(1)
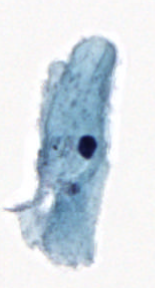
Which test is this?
Cervical Pap test under the microscope.
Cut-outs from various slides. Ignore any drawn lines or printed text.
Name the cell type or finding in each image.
The finding here is intermediate squamous cell(s).
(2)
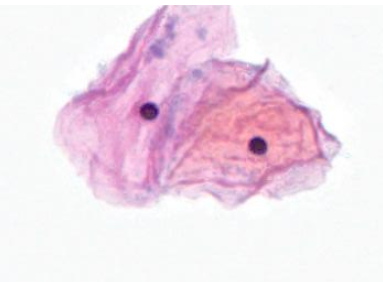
Read as superficial squamous cell(s).
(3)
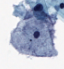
Gardnerella vaginalis (shift in flora suggestive of bacterial vaginosis).
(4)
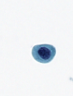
Parabasal cell(s).
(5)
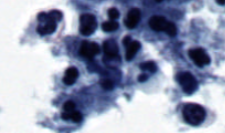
The finding here is neutrophil(s).